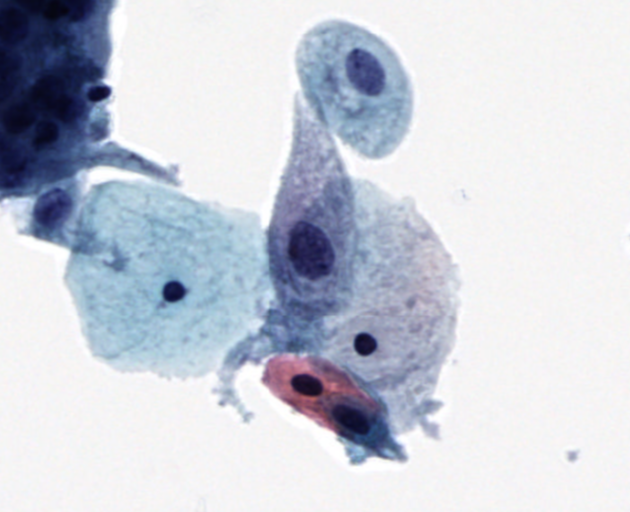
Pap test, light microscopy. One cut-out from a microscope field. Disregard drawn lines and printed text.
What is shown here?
Read as squamous metaplasia.